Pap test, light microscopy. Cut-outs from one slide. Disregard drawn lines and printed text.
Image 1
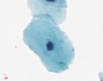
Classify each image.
The finding here is intermediate squamous cell(s).
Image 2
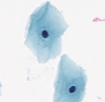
Interpretation: intermediate squamous cell(s).
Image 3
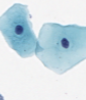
This shows intermediate squamous cell(s).
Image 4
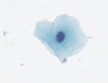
Read as intermediate squamous cell(s).
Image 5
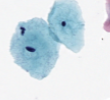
Interpretation: intermediate squamous cell(s).
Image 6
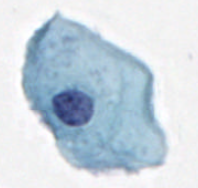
Intermediate squamous cell(s). Category: normal cellular component.